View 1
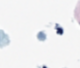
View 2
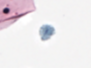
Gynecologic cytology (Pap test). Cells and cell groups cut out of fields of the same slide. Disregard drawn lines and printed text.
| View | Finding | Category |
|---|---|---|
| 1 | Trichomonas vaginalis | organism |
| 2 | Trichomonas vaginalis | organism |